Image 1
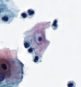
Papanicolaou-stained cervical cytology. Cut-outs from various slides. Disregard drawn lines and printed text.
The finding here is squamous cell(s) with a perinuclear halo.
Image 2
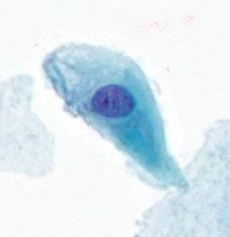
Seen here: squamous metaplasia (category: non-neoplastic finding).
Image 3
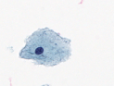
Interpretation: intermediate squamous cell(s).
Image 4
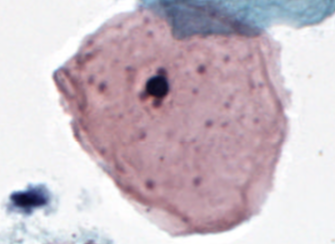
This shows superficial squamous cell(s).